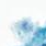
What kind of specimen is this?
Gynecologic cytology (Pap test).
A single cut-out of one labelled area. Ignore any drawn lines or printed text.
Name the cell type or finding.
The finding here is Trichomonas vaginalis.